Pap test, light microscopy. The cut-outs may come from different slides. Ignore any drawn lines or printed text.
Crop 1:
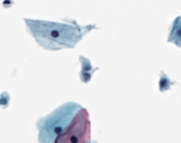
Finding: Trichomonas vaginalis
Category: organism
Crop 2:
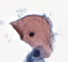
Finding: superficial squamous cell(s)
Category: normal cellular component
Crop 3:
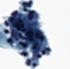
Finding: neutrophil(s)
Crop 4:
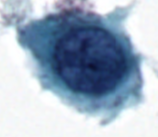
Finding: atypical squamous cells of undetermined significance (ASC-US)
Category: epithelial cell abnormality, squamous
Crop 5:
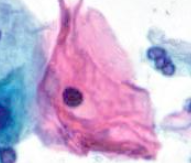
Finding: superficial squamous cell(s)
Category: normal cellular component
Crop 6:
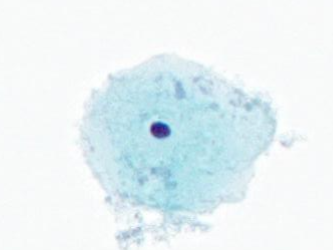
Finding: superficial squamous cell(s)
Category: normal cellular component
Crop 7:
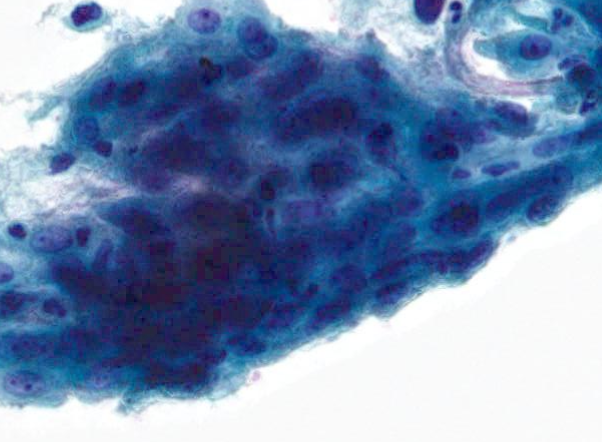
Finding: squamous metaplasia
Category: non-neoplastic finding
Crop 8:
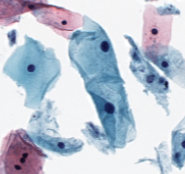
Finding: Gardnerella vaginalis (shift in flora suggestive of bacterial vaginosis)
Category: organism